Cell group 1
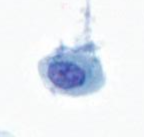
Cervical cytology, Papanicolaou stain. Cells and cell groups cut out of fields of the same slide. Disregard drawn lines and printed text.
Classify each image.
The finding here is parabasal cell(s).
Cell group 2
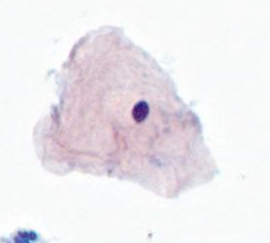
Interpretation: superficial squamous cell(s).
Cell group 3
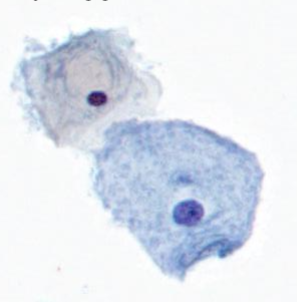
Seen here: Gardnerella vaginalis (category: organism).
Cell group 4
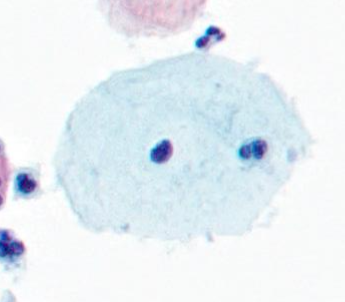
Interpretation: superficial squamous cell(s).
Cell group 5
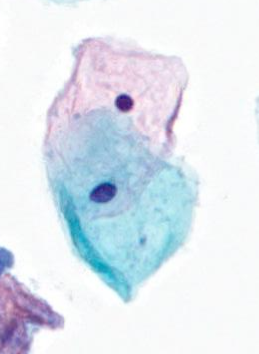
Superficial squamous cell(s). Category: normal cellular component.